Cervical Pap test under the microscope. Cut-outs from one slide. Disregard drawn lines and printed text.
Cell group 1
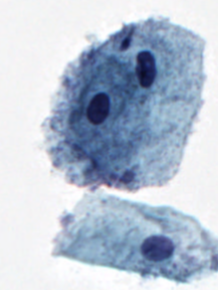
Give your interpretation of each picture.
Intermediate squamous cell(s).
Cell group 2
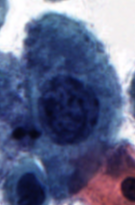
This shows LSIL.
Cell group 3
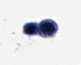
Seen here: ASC-H (category: epithelial cell abnormality, squamous).
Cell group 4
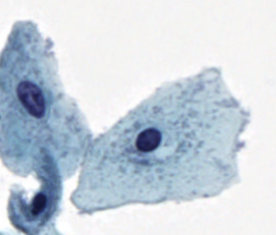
Intermediate squamous cell(s). Category: normal cellular component.